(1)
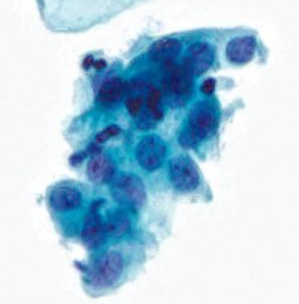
Papanicolaou-stained cervical cytology.
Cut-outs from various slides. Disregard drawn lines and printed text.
Finding: endocervical glandular cell(s)
Category: normal cellular component
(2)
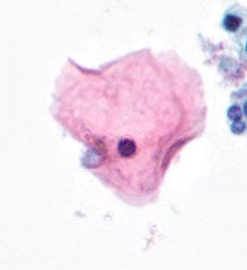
Finding: superficial squamous cell(s)
Category: normal cellular component
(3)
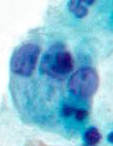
Finding: endocervical glandular cell(s)
Category: normal cellular component
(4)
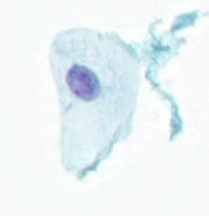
Finding: intermediate squamous cell(s)
Category: normal cellular component
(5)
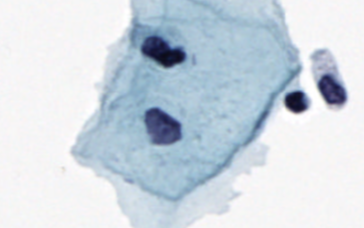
Finding: intermediate squamous cell(s)
Category: normal cellular component